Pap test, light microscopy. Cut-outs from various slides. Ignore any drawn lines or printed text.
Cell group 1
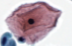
Superficial squamous cell(s). Category: normal cellular component.
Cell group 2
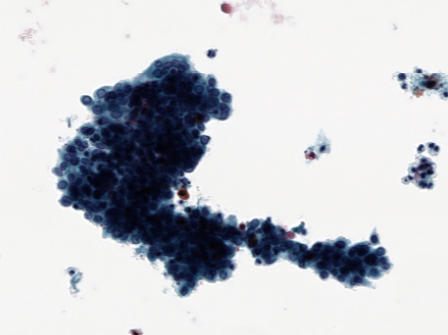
The finding here is high-grade squamous intraepithelial lesion (HSIL).
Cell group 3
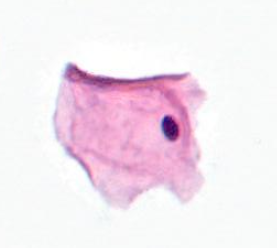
Seen here: superficial squamous cell(s) (category: normal cellular component).
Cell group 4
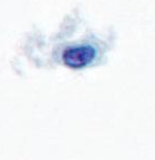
This shows neutrophil(s).
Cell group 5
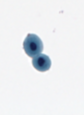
This shows parabasal cell(s).